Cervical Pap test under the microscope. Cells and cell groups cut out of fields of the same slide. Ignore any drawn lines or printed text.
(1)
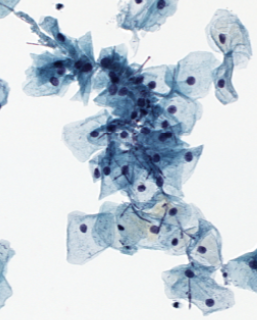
Read as fungal organisms morphologically consistent with Candida spp.
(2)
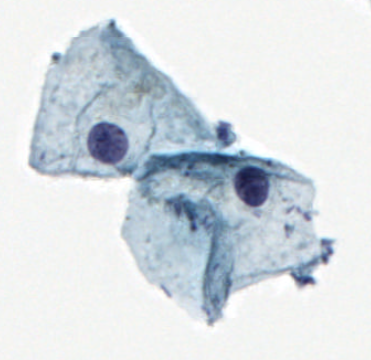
Interpretation: intermediate squamous cell(s).
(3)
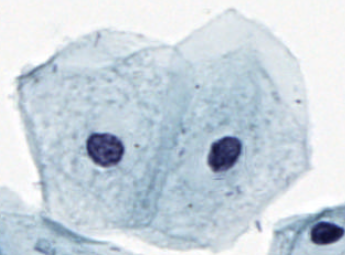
Interpretation: intermediate squamous cell(s).
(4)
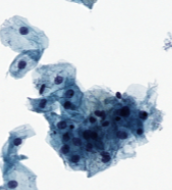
Intermediate squamous cell(s).
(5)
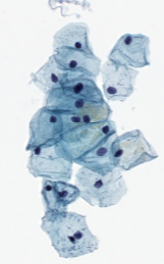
Read as intermediate squamous cell(s).
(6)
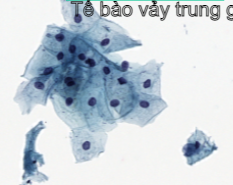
Intermediate squamous cell(s).